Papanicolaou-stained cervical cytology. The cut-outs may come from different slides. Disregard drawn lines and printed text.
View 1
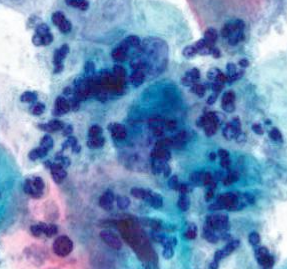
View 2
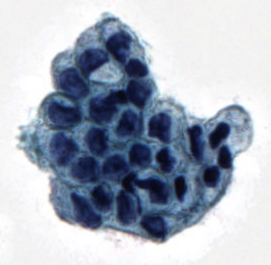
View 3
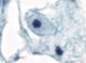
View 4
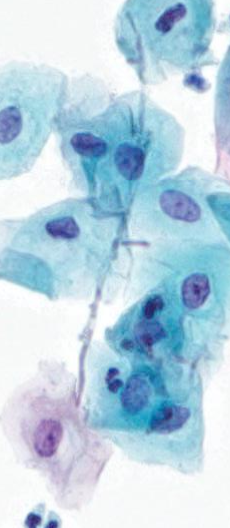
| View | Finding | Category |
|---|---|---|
| 1 | polymorphonuclear neutrophil(s) | - |
| 2 | endocervical cell(s) | normal cellular component |
| 3 | intermediate squamous cell(s) | normal cellular component |
| 4 | fungal organisms morphologically consistent with Candida spp. | organism |